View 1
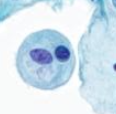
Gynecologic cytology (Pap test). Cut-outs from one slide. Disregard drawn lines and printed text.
Intermediate squamous cell(s). Category: normal cellular component.
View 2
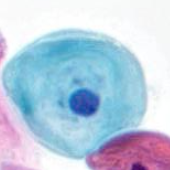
Seen here: intermediate squamous cell(s) (category: normal cellular component).
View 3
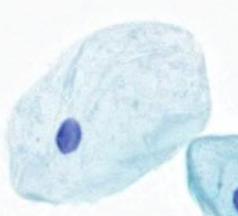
Intermediate squamous cell(s). Category: normal cellular component.
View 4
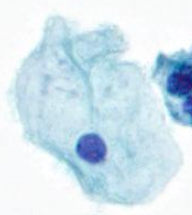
Seen here: intermediate squamous cell(s) (category: normal cellular component).
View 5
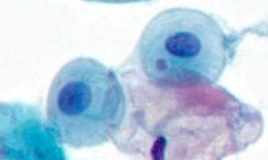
Seen here: parabasal cell(s) (category: normal cellular component).
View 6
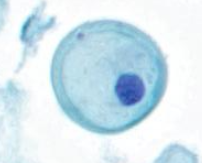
Parabasal cell(s).
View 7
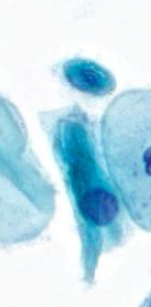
Squamous metaplasia.
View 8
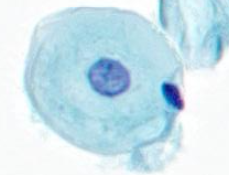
Interpretation: intermediate squamous cell(s).